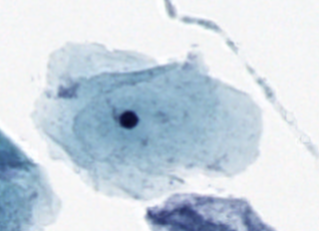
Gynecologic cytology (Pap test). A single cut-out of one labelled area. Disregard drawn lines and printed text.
The finding here is superficial squamous cell(s).